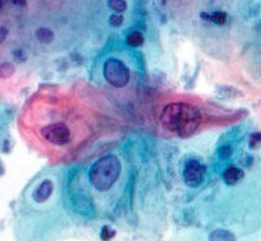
Gynecologic cytology (Pap test).
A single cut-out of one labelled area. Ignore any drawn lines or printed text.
Read as atypical squamous cells of undetermined significance (ASC-US).